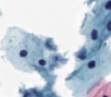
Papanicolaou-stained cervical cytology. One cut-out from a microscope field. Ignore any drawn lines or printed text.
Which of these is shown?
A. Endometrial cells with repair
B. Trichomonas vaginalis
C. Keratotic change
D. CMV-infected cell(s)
B. Trichomonas vaginalis